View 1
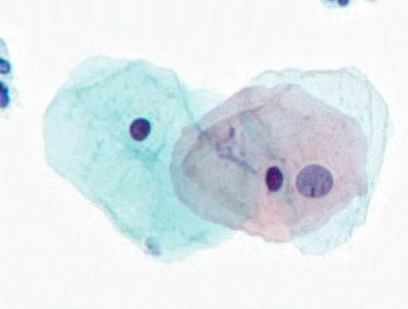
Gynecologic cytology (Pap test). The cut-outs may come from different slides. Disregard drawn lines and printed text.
Seen here: superficial squamous cell(s) (category: normal cellular component).
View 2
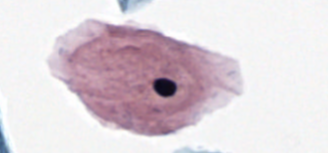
The finding here is superficial squamous cell(s).